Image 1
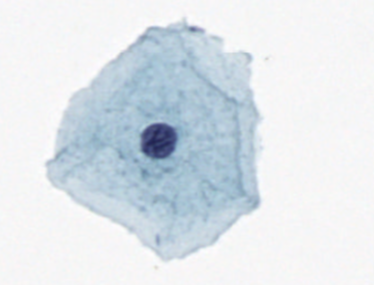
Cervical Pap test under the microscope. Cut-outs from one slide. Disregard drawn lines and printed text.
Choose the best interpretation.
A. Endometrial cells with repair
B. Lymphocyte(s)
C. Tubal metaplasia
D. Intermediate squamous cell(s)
D. Intermediate squamous cell(s)
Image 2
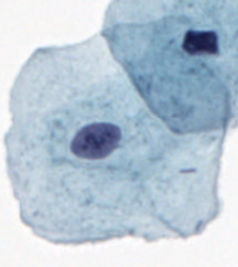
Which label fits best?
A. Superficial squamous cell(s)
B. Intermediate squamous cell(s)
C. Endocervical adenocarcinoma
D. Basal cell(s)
B. Intermediate squamous cell(s)
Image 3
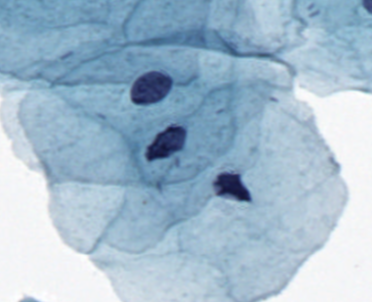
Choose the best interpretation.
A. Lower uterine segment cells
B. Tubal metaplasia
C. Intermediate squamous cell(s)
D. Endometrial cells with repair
C. Intermediate squamous cell(s)